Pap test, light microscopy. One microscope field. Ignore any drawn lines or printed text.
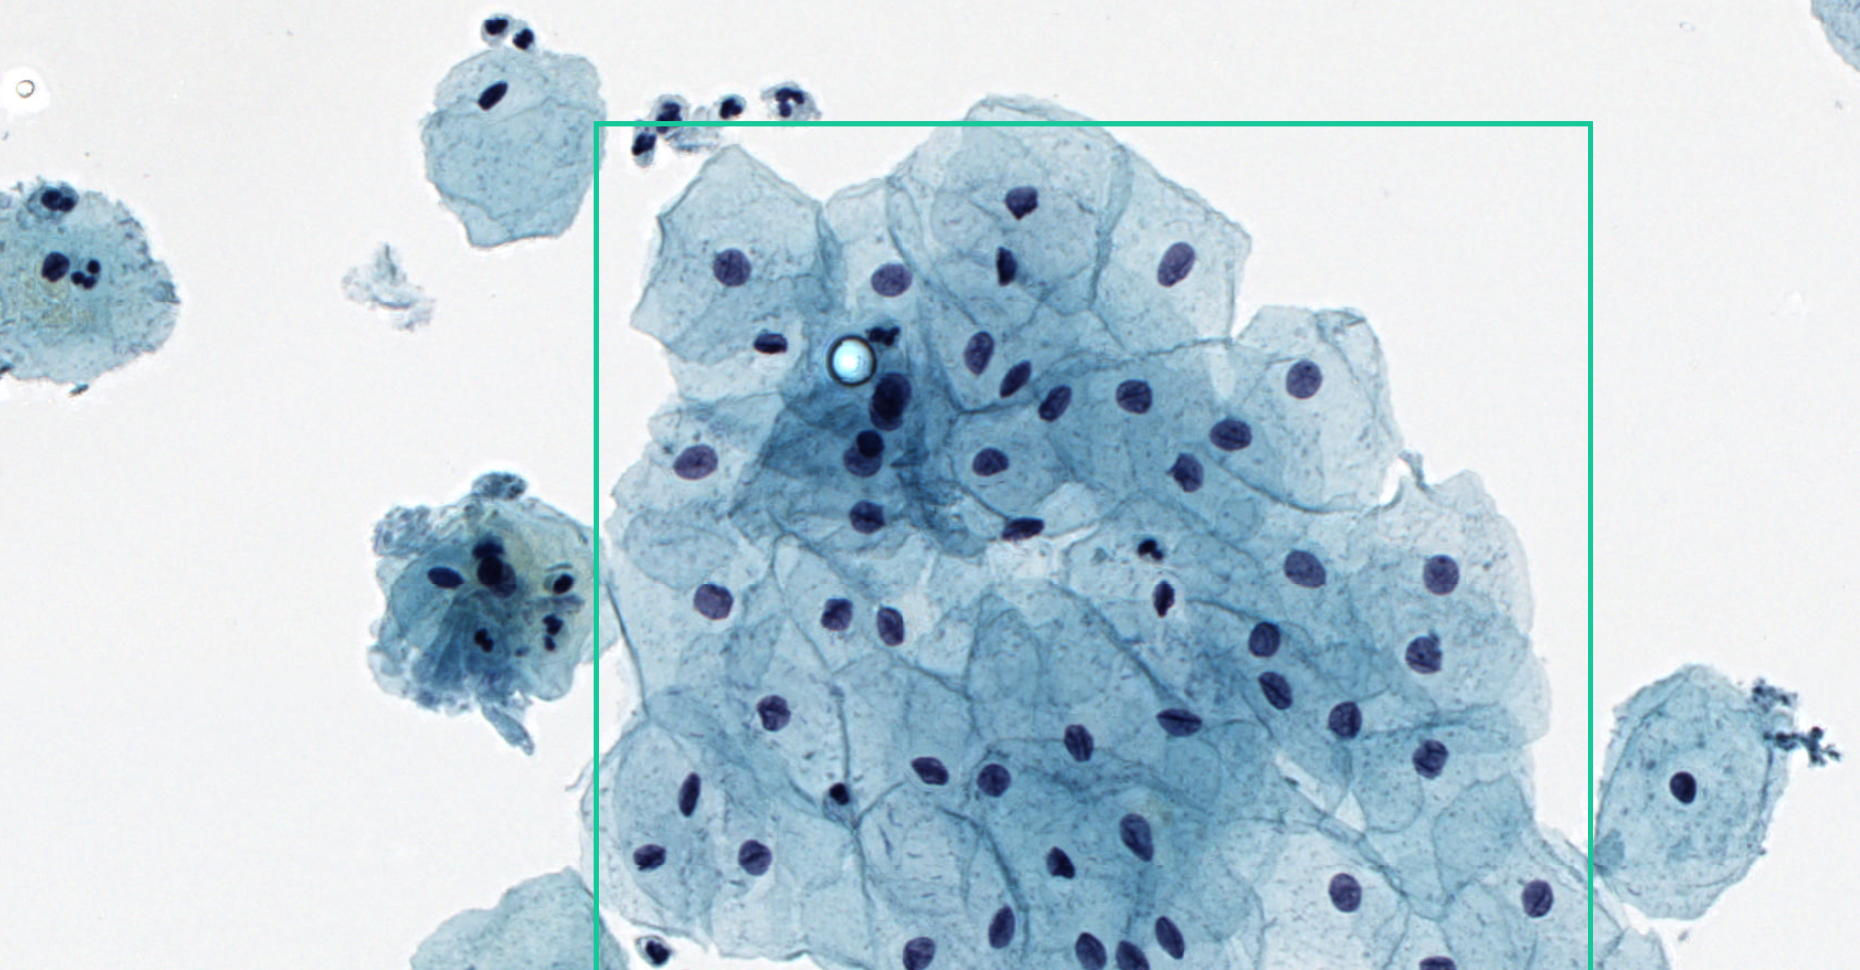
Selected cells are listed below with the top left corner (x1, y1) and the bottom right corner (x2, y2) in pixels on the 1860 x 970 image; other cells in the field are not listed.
1. Intermediate squamous cell(s): x1=387, y1=36, x2=627, y2=251
2. Intermediate squamous cell(s): x1=596, y1=124, x2=1591, y2=970
3. Intermediate squamous cell(s): x1=1598, y1=645, x2=1789, y2=932